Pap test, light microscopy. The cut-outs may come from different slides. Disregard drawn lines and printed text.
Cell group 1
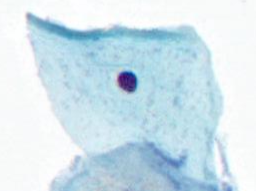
Finding: intermediate squamous cell(s)
Category: normal cellular component
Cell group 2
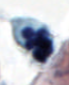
Finding: neutrophil(s)
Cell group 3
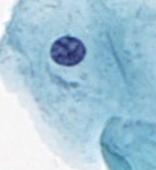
Finding: intermediate squamous cell(s)
Category: normal cellular component